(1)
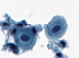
Cervical Pap test under the microscope.
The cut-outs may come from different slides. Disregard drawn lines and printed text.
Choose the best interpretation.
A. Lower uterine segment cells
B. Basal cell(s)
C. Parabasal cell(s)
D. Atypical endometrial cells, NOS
C. Parabasal cell(s)
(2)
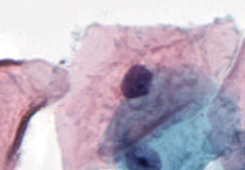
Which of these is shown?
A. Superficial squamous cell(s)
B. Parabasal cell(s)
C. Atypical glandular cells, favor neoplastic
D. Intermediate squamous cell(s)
D. Intermediate squamous cell(s)
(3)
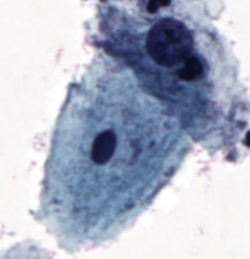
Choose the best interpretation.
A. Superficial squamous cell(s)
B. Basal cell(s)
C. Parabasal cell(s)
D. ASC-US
A. Superficial squamous cell(s)